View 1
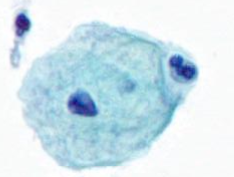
Papanicolaou-stained cervical cytology.
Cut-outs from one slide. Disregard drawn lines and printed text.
The finding here is intermediate squamous cell(s).
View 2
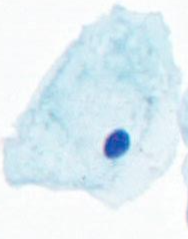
This shows intermediate squamous cell(s).
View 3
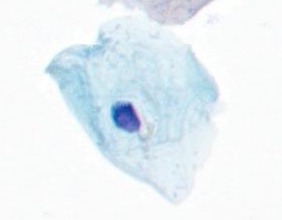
Intermediate squamous cell(s).
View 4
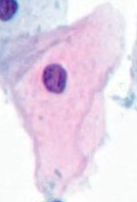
Superficial squamous cell(s).
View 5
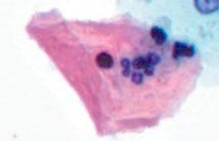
Read as superficial squamous cell(s).